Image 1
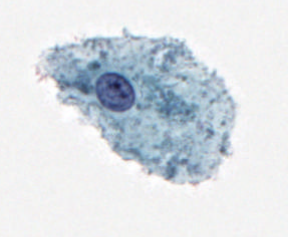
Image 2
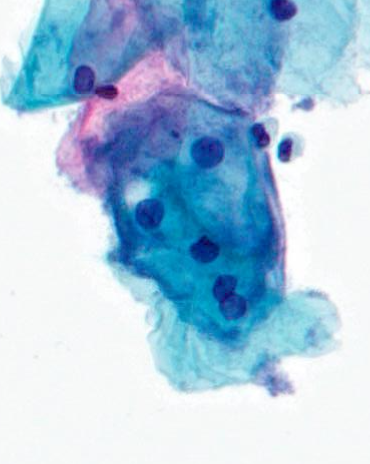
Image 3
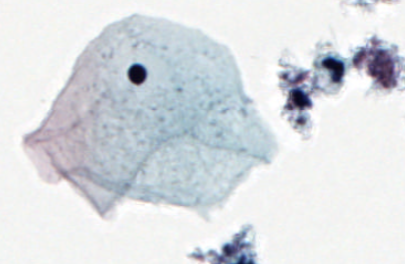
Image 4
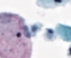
Pap test, light microscopy.
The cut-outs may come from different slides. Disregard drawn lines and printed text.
Image 1: intermediate squamous cell(s)
Image 2: intermediate squamous cell(s)
Image 3: superficial squamous cell(s)
Image 4: Trichomonas vaginalis